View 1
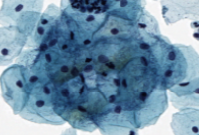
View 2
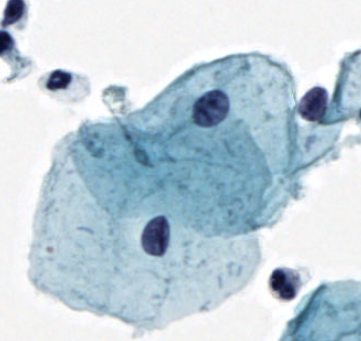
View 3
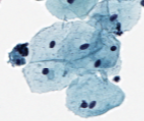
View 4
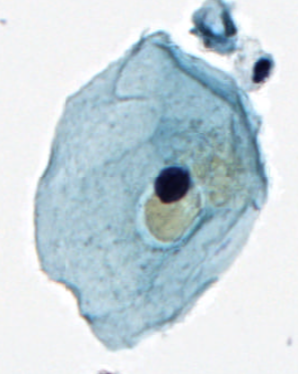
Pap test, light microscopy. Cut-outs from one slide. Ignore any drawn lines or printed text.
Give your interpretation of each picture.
View 1: intermediate squamous cell(s)
View 2: intermediate squamous cell(s)
View 3: intermediate squamous cell(s)
View 4: intermediate squamous cell(s)